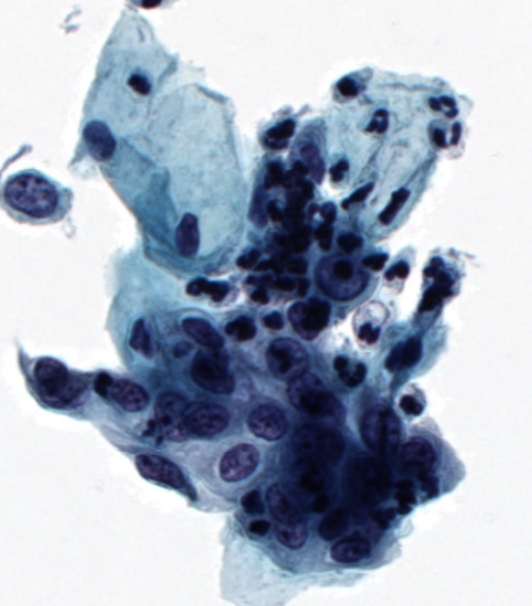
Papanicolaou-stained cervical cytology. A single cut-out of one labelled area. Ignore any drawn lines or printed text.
Finding: high-grade squamous intraepithelial lesion (HSIL)
Category: epithelial cell abnormality, squamous